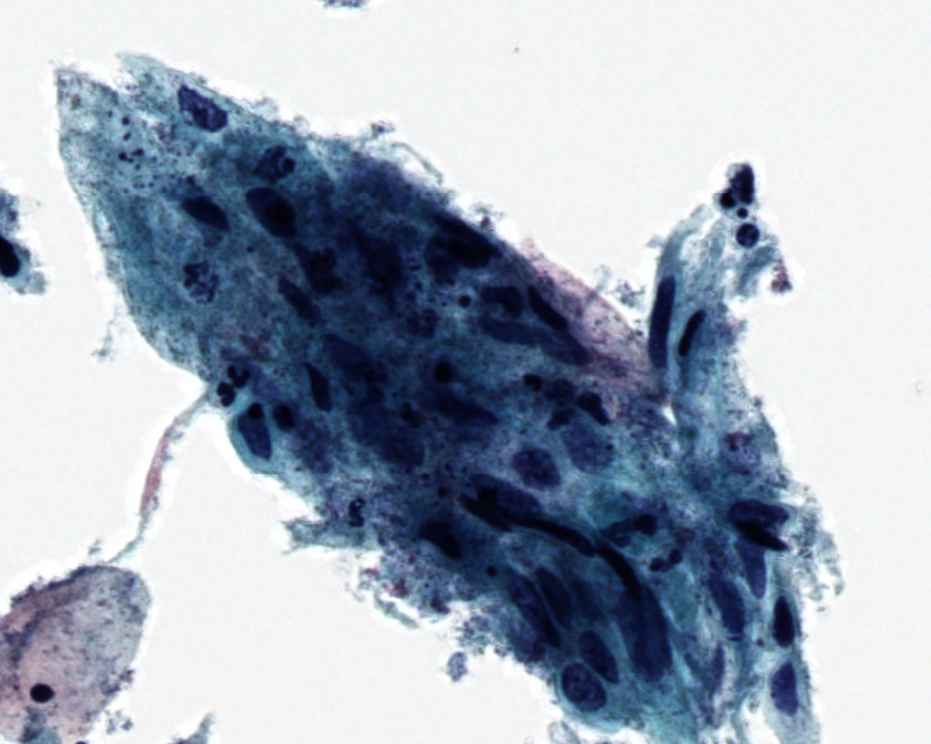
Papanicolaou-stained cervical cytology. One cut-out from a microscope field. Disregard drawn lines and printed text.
Squamous cell carcinoma (SCC).